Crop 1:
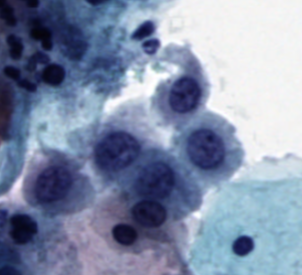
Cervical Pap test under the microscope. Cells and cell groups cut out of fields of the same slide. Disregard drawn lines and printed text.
Squamous metaplasia.
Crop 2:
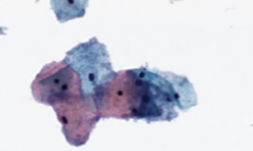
The finding here is Gardnerella vaginalis.
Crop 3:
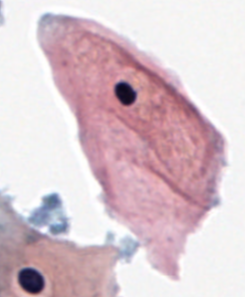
Read as superficial squamous cell(s).